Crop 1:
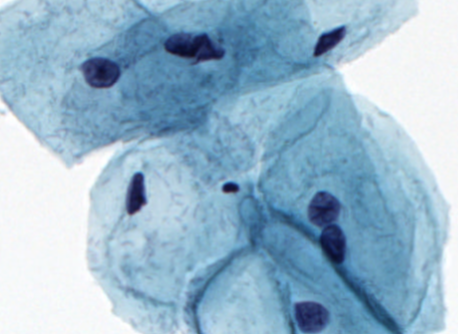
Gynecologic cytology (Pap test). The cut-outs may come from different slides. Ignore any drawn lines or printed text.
Intermediate squamous cell(s).
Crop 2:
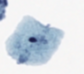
Read as Gardnerella vaginalis (shift in flora suggestive of bacterial vaginosis).
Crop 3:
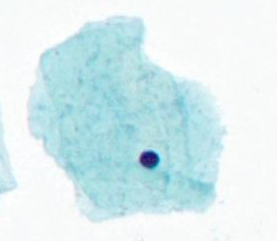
Read as superficial squamous cell(s).
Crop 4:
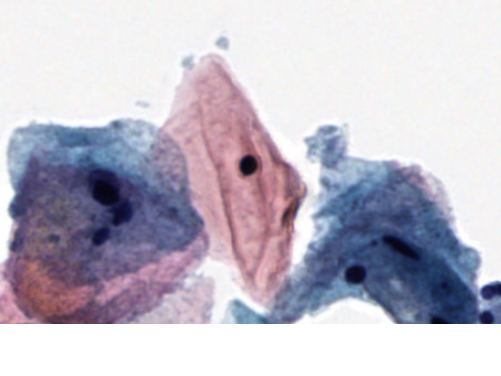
Seen here: Gardnerella vaginalis (shift in flora suggestive of bacterial vaginosis) (category: organism).
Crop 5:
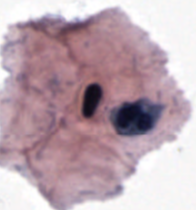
Seen here: superficial squamous cell(s) (category: normal cellular component).
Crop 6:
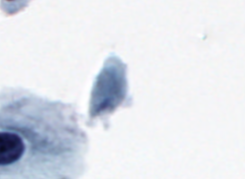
Trichomonas vaginalis.